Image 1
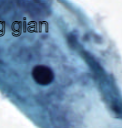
Papanicolaou-stained cervical cytology.
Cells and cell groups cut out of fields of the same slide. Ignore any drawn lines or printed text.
Finding: intermediate squamous cell(s)
Category: normal cellular component
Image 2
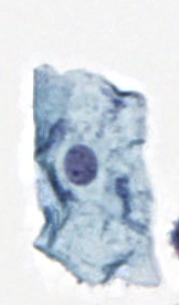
Finding: intermediate squamous cell(s)
Category: normal cellular component
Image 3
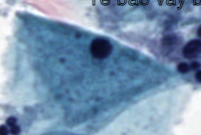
Finding: superficial squamous cell(s)
Category: normal cellular component
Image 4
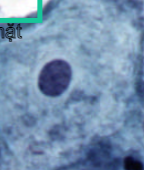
Finding: intermediate squamous cell(s)
Category: normal cellular component
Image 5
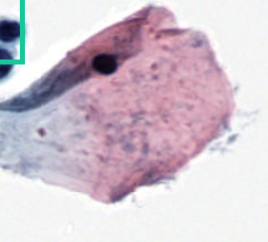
Finding: superficial squamous cell(s)
Category: normal cellular component